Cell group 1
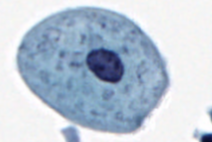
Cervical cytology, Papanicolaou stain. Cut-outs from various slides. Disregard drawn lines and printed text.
Read as squamous metaplasia.
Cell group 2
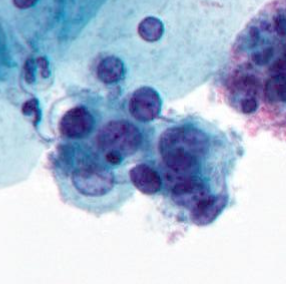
Read as HSIL.
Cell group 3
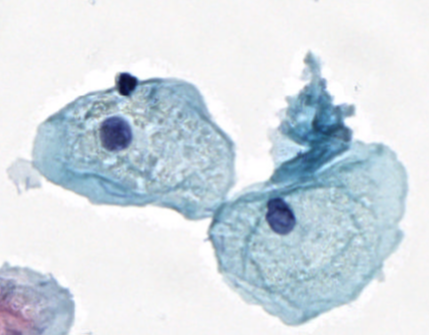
Interpretation: intermediate squamous cell(s).
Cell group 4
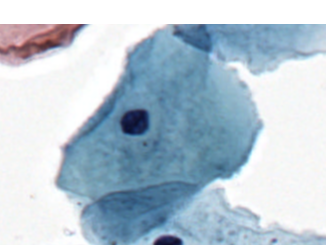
The finding here is intermediate squamous cell(s).
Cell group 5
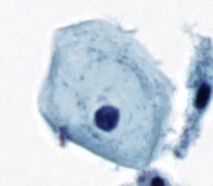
Intermediate squamous cell(s). Category: normal cellular component.
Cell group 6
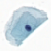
Read as intermediate squamous cell(s).
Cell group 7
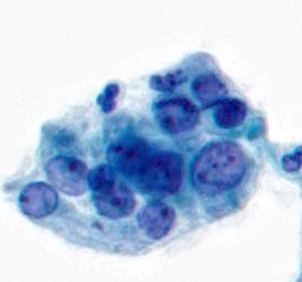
The finding here is endocervical glandular cell(s).
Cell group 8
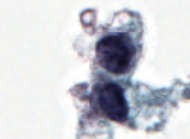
HSIL.